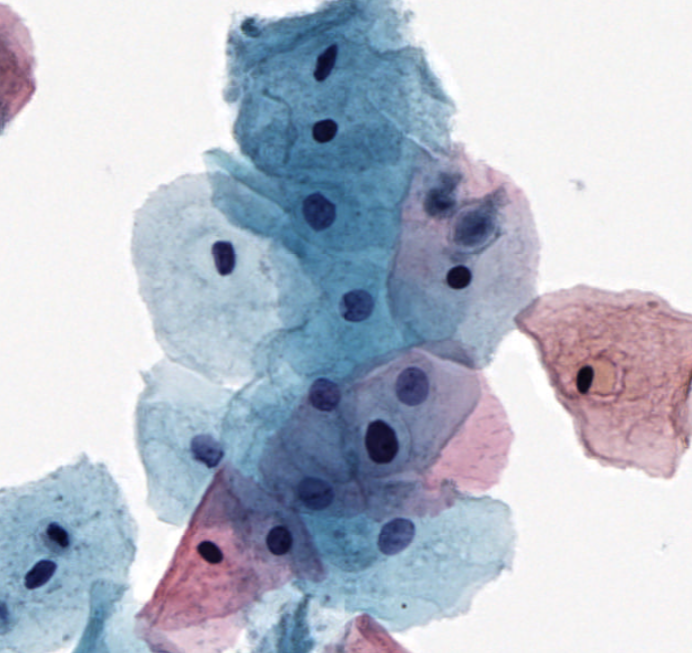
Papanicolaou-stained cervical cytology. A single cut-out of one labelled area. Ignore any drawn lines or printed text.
Read as intermediate squamous cell(s).